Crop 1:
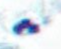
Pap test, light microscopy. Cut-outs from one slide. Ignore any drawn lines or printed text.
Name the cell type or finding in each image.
This shows neutrophil(s).
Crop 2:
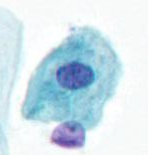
Squamous metaplasia. Category: non-neoplastic finding.